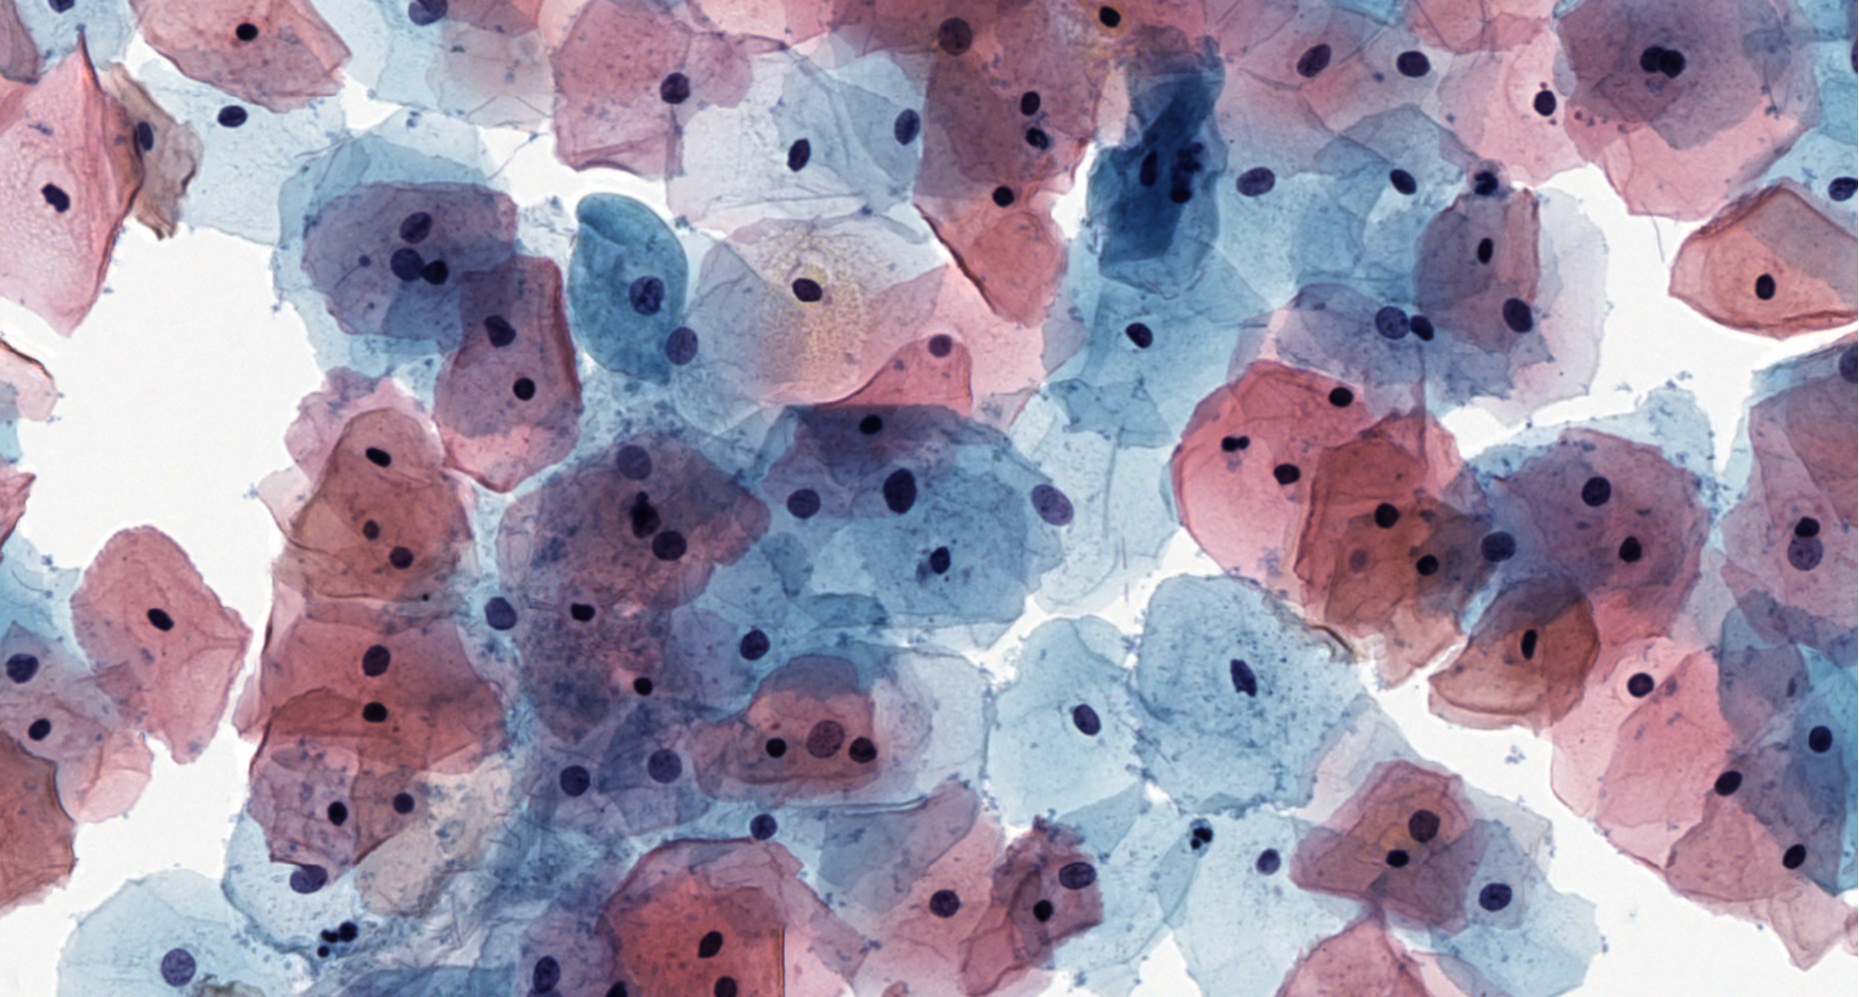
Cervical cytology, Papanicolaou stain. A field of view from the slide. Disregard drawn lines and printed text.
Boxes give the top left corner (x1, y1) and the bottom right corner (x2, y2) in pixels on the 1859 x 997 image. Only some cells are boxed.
- x1=52, y1=508, x2=277, y2=784: superficial squamous cell(s)
- x1=542, y1=174, x2=703, y2=399: intermediate squamous cell(s)
- x1=1127, y1=545, x2=1422, y2=832: superficial squamous cell(s)
- x1=1645, y1=150, x2=1857, y2=362: superficial squamous cell(s)